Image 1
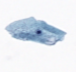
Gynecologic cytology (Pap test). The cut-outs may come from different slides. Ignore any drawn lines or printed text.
Superficial squamous cell(s).
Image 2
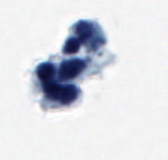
The finding here is polymorphonuclear neutrophil(s).
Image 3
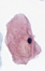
Interpretation: superficial squamous cell(s).
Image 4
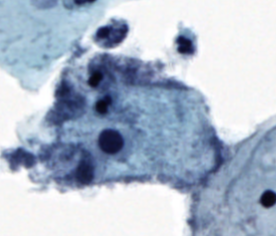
The finding here is Gardnerella vaginalis (shift in flora suggestive of bacterial vaginosis).
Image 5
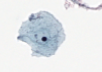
This shows superficial squamous cell(s).